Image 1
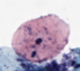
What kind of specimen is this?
Cervical cytology, Papanicolaou stain.
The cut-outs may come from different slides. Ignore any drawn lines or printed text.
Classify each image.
This shows superficial squamous cell(s).
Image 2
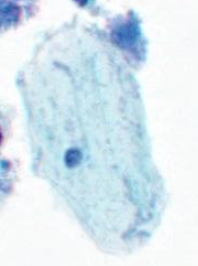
Interpretation: superficial squamous cell(s).
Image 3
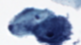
Seen here: shift in flora suggestive of bacterial vaginosis (category: organism).